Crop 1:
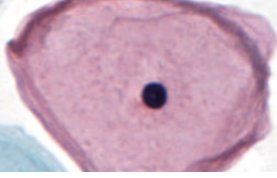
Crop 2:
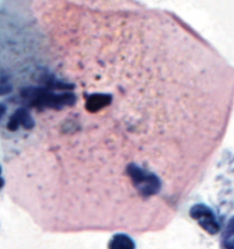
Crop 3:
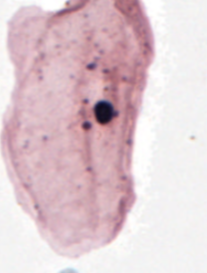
Gynecologic cytology (Pap test).
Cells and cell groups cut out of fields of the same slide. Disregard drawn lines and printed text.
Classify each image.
Crop 1: superficial squamous cell(s)
Crop 2: superficial squamous cell(s)
Crop 3: superficial squamous cell(s)